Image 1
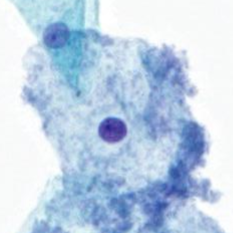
Cervical cytology, Papanicolaou stain.
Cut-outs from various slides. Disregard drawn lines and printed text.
The finding here is Gardnerella vaginalis (shift in flora suggestive of bacterial vaginosis).
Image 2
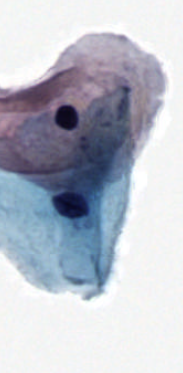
This shows intermediate squamous cell(s).
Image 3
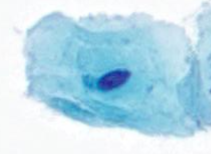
The finding here is superficial squamous cell(s).
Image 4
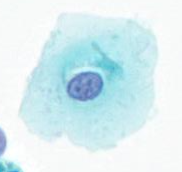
Intermediate squamous cell(s).
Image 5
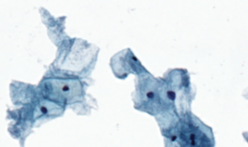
The finding here is Gardnerella vaginalis (shift in flora suggestive of bacterial vaginosis).
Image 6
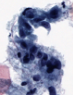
Read as endocervical glandular cell(s).
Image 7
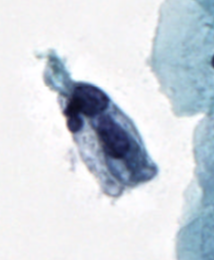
Endocervical glandular cell(s).
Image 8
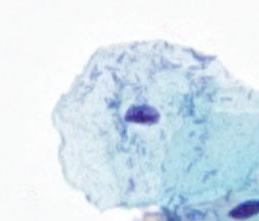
Seen here: intermediate squamous cell(s) (category: normal cellular component).